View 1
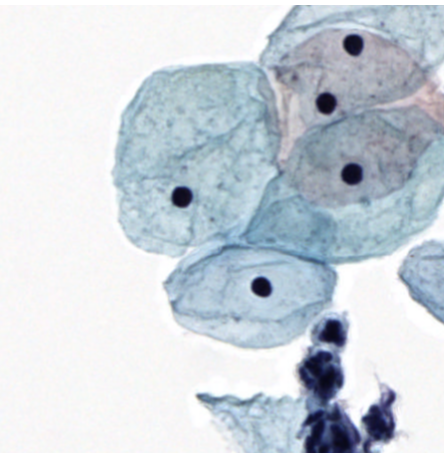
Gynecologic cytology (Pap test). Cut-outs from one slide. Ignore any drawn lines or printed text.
{"finding": "superficial squamous cell(s)", "category": "normal cellular component"}
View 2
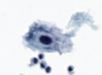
{"finding": "LSIL", "category": "epithelial cell abnormality, squamous"}
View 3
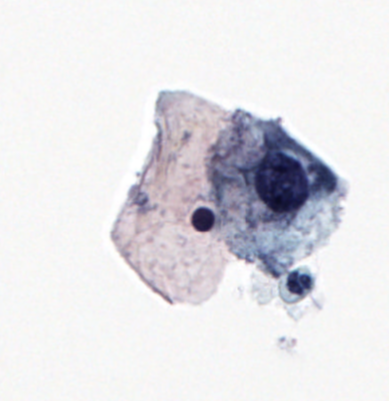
{"finding": "LSIL", "category": "epithelial cell abnormality, squamous"}
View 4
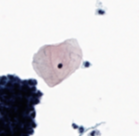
{"finding": "superficial squamous cell(s)", "category": "normal cellular component"}
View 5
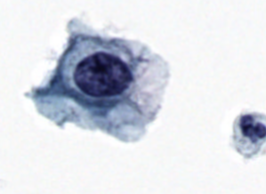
{"finding": "LSIL", "category": "epithelial cell abnormality, squamous"}